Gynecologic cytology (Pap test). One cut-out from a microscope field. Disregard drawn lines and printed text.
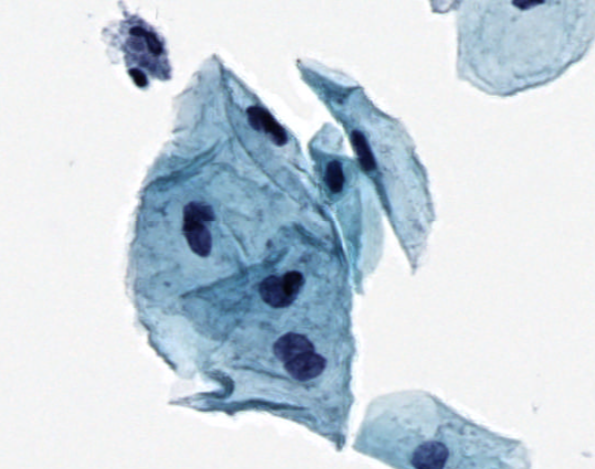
Intermediate squamous cell(s). Category: normal cellular component.